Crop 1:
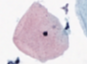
Cervical cytology, Papanicolaou stain.
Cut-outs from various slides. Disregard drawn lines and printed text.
{"finding": "superficial squamous cell(s)", "category": "normal cellular component"}
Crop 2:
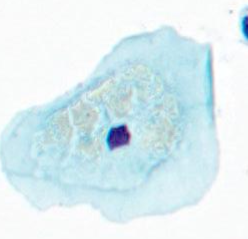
{"finding": "superficial squamous cell(s)", "category": "normal cellular component"}
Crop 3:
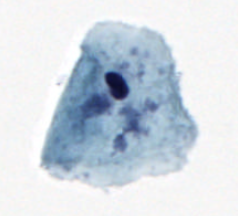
{"finding": "intermediate squamous cell(s)", "category": "normal cellular component"}
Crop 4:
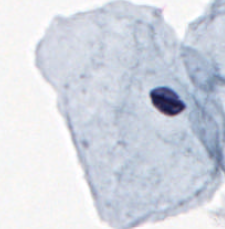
{"finding": "intermediate squamous cell(s)", "category": "normal cellular component"}
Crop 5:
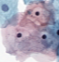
{"finding": "superficial squamous cell(s)", "category": "normal cellular component"}